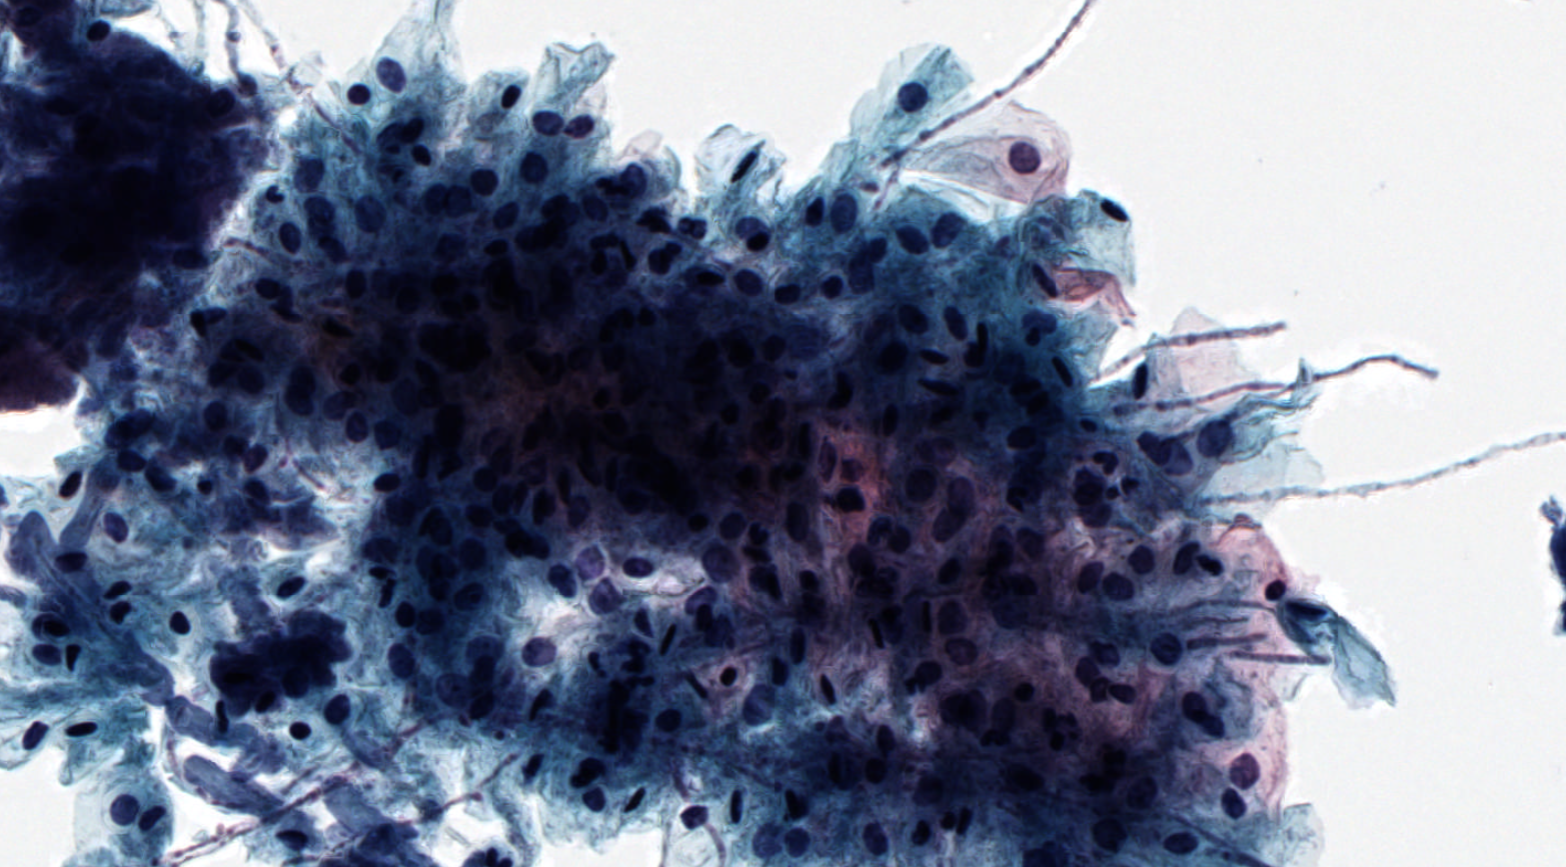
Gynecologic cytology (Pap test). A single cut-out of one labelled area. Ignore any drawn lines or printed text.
Seen here: Candida spp. (category: organism).